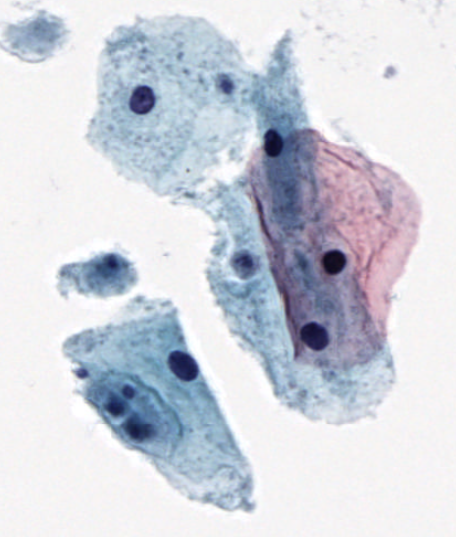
Papanicolaou-stained cervical cytology.
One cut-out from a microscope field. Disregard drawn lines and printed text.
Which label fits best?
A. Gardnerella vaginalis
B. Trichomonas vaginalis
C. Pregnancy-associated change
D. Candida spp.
A. Gardnerella vaginalis